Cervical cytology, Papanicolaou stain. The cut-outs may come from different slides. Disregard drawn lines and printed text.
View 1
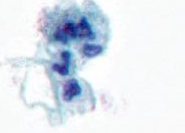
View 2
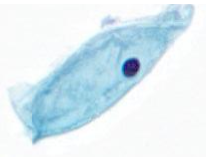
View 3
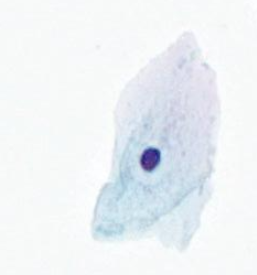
View 1: polymorphonuclear neutrophil(s)
View 2: intermediate squamous cell(s)
View 3: superficial squamous cell(s)